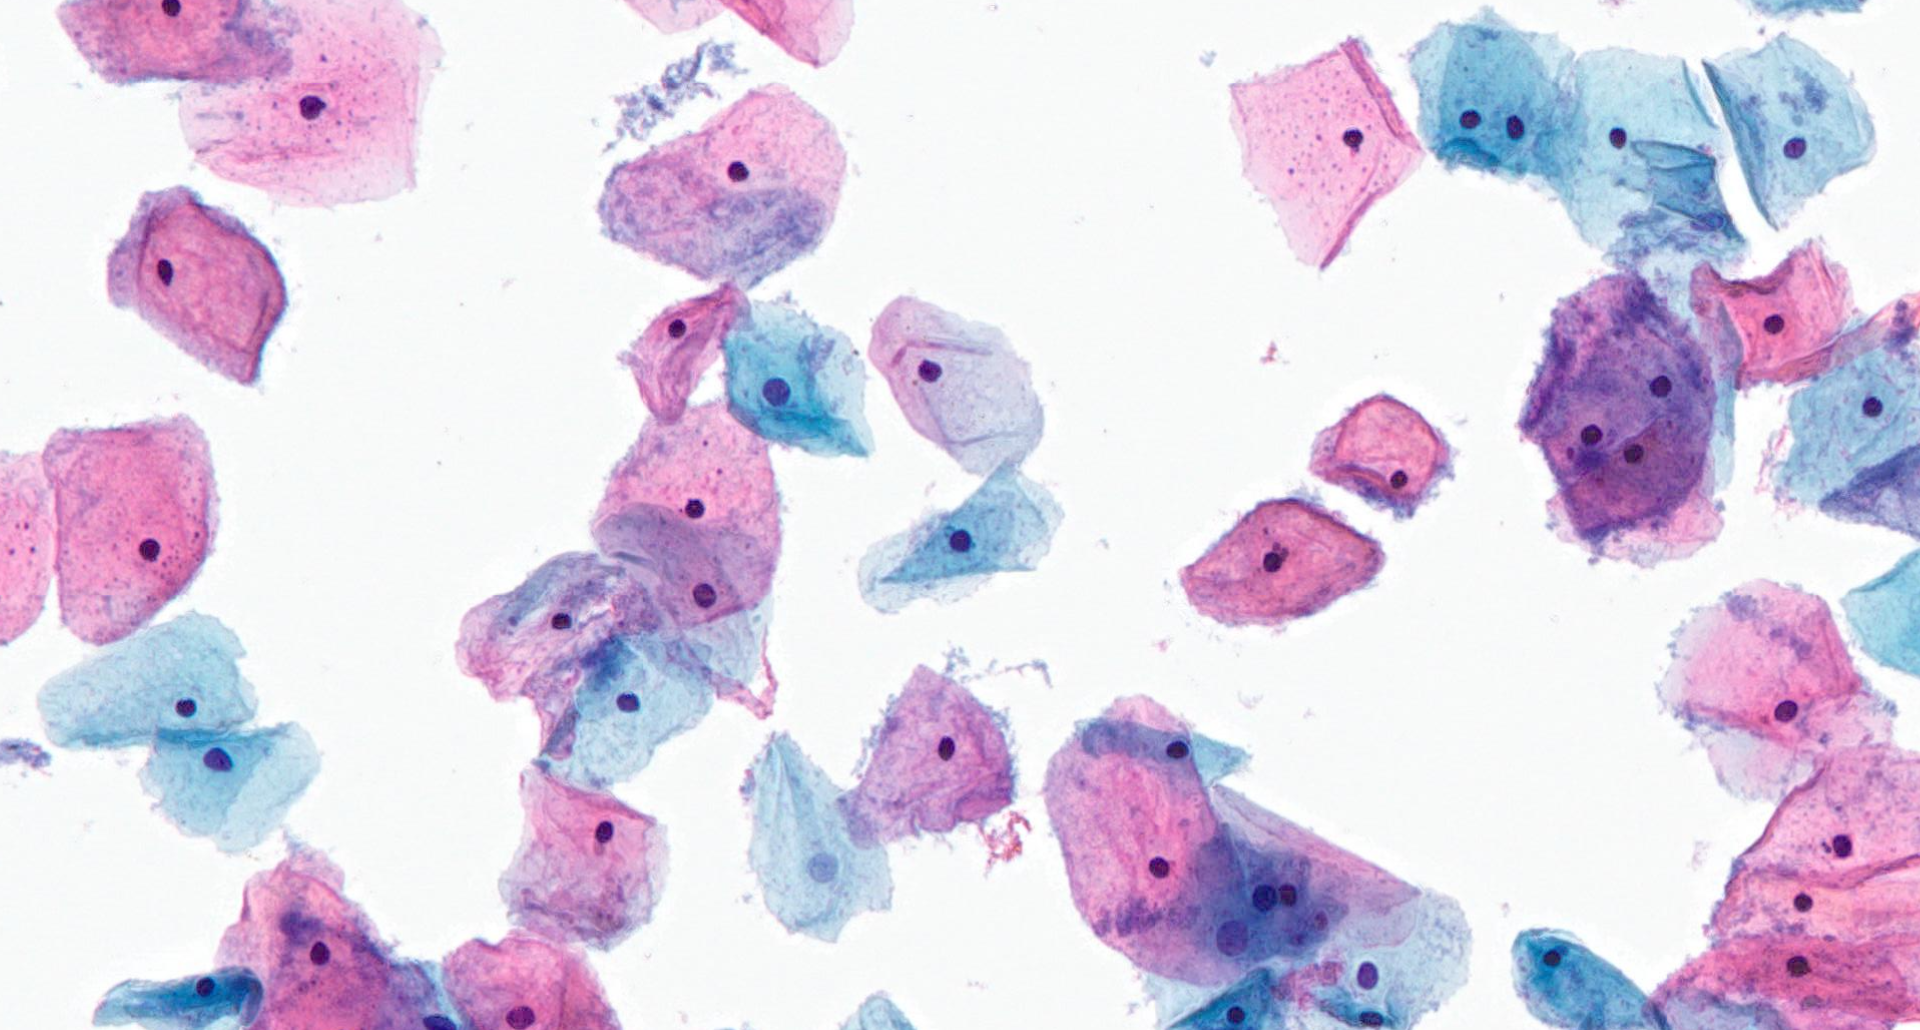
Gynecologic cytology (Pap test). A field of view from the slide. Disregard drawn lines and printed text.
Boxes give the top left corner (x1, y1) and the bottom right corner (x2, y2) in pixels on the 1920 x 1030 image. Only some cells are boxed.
1. Superficial squamous cell(s): x1=96, y1=173, x2=300, y2=394
2. Gardnerella vaginalis: x1=570, y1=38, x2=865, y2=303
3. Gardnerella vaginalis: x1=824, y1=645, x2=1047, y2=876
4. Superficial squamous cell(s): x1=1198, y1=12, x2=1444, y2=287
5. Gardnerella vaginalis: x1=1297, y1=360, x2=1480, y2=536